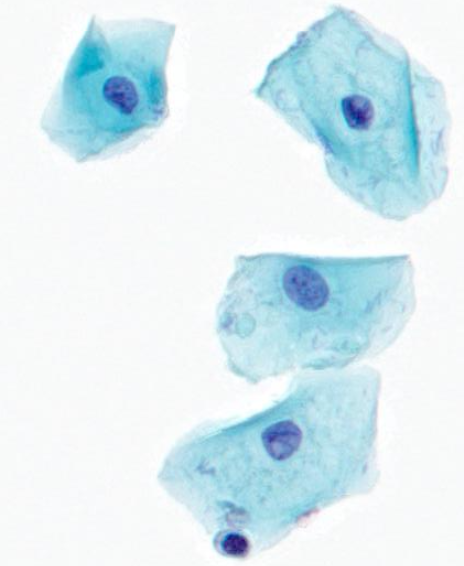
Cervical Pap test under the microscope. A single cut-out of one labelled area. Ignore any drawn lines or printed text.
Finding: intermediate squamous cell(s)
Category: normal cellular component